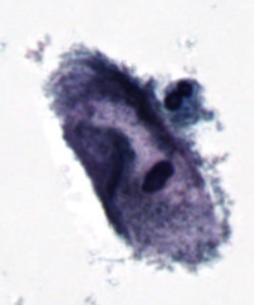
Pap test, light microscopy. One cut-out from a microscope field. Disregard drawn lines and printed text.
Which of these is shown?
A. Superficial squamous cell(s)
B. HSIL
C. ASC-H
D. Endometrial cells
A. Superficial squamous cell(s)